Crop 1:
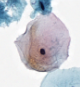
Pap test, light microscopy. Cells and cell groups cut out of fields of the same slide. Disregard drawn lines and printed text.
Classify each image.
This shows superficial squamous cell(s).
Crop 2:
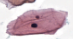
This shows superficial squamous cell(s).